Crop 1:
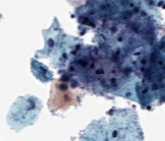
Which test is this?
Papanicolaou-stained cervical cytology.
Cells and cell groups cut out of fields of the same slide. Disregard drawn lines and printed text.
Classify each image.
Seen here: Gardnerella vaginalis (category: organism).
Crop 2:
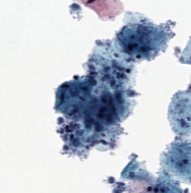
Interpretation: Gardnerella vaginalis.
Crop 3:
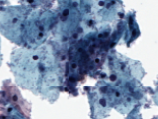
Gardnerella vaginalis. Category: organism.
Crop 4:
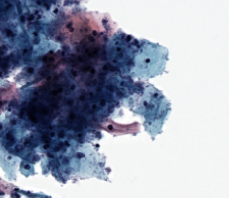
Read as Gardnerella vaginalis.
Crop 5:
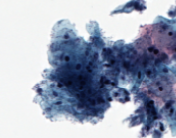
Gardnerella vaginalis. Category: organism.